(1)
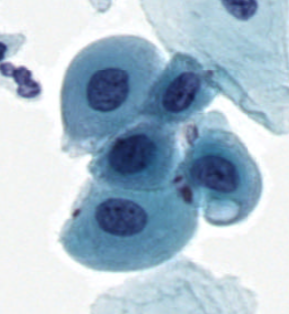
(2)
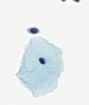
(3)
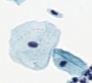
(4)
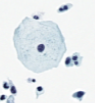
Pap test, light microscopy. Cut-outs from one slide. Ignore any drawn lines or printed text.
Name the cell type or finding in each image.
Image 1: squamous metaplasia
Image 2: superficial squamous cell(s)
Image 3: intermediate squamous cell(s)
Image 4: intermediate squamous cell(s)